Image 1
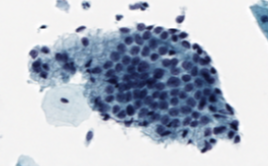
Pap test, light microscopy.
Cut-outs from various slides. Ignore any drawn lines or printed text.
Seen here: endocervical cell(s) (category: normal cellular component).
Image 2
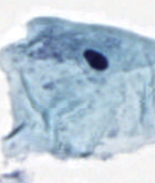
This shows superficial squamous cell(s).
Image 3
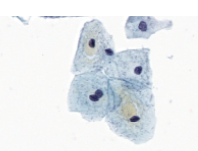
The finding here is intermediate squamous cell(s).
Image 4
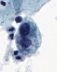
LSIL.
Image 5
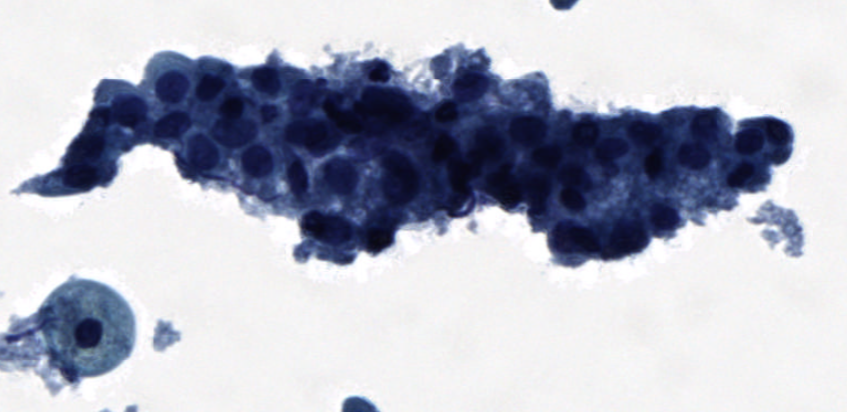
Interpretation: parabasal cell(s).